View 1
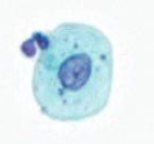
Papanicolaou-stained cervical cytology.
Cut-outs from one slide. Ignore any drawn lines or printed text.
Finding: squamous metaplasia
Category: non-neoplastic finding
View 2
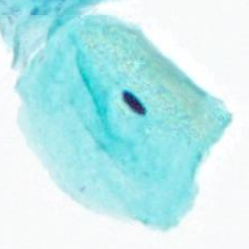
Finding: superficial squamous cell(s)
Category: normal cellular component
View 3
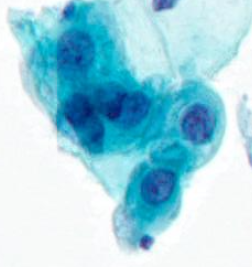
Finding: ASC-H
Category: epithelial cell abnormality, squamous
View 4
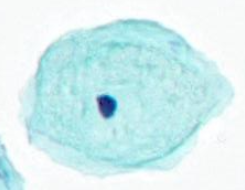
Finding: superficial squamous cell(s)
Category: normal cellular component
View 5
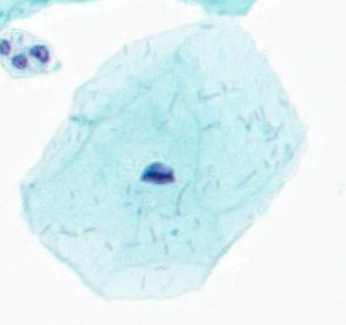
Finding: superficial squamous cell(s)
Category: normal cellular component
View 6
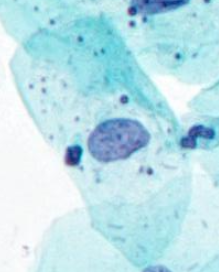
Finding: low-grade squamous intraepithelial lesion (LSIL)
Category: epithelial cell abnormality, squamous
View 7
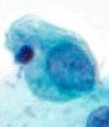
Finding: high-grade squamous intraepithelial lesion (HSIL)
Category: epithelial cell abnormality, squamous
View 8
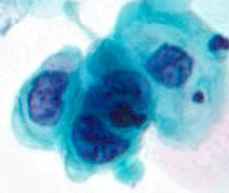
Finding: high-grade squamous intraepithelial lesion (HSIL)
Category: epithelial cell abnormality, squamous